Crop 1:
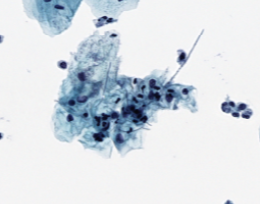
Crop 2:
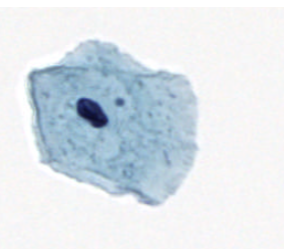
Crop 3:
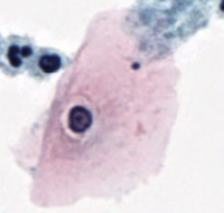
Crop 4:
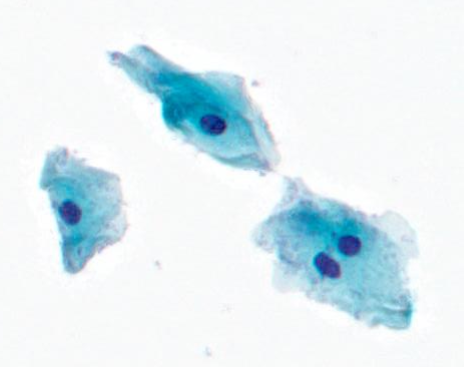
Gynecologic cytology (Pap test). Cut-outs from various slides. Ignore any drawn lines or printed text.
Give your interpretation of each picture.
Crop 1: Candida spp.
Crop 2: intermediate squamous cell(s)
Crop 3: superficial squamous cell(s)
Crop 4: intermediate squamous cell(s)